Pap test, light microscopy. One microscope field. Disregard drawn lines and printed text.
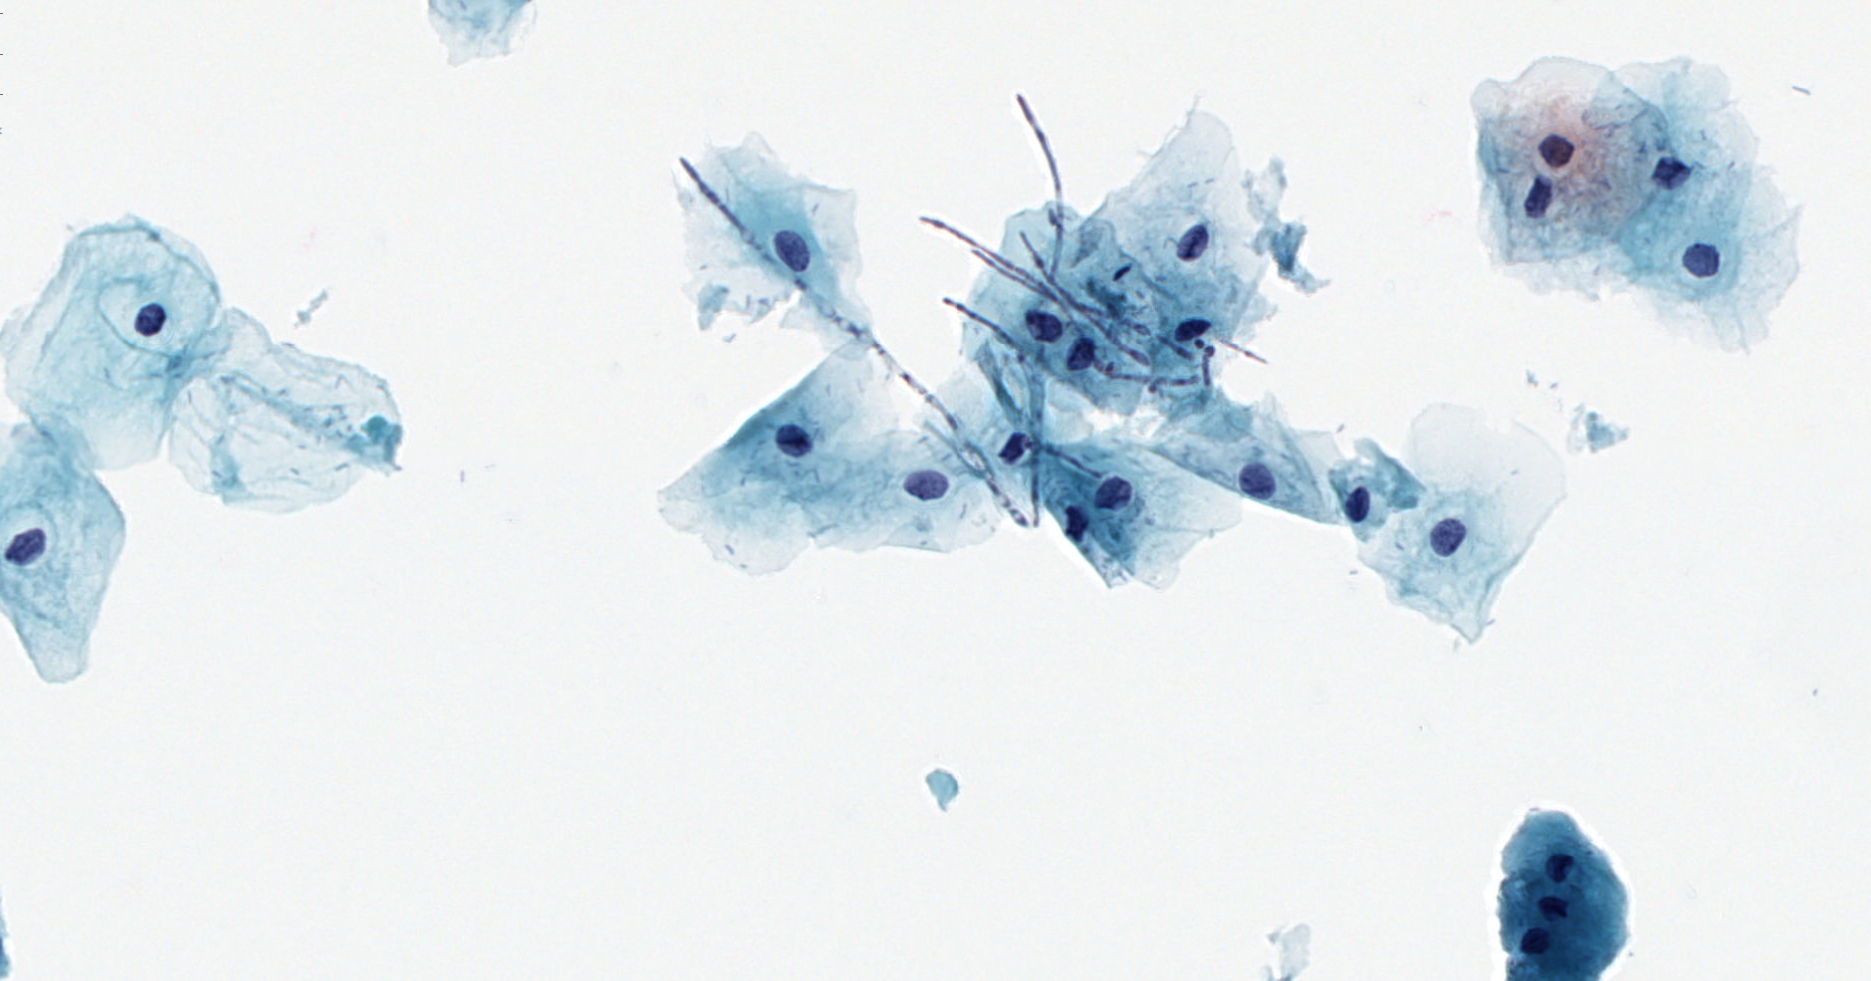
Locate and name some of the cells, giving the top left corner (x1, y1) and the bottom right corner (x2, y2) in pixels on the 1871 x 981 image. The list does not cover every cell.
1. Intermediate squamous cell(s): x1=11, y1=200, x2=242, y2=517
2. Candida spp.: x1=609, y1=67, x2=1354, y2=593